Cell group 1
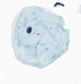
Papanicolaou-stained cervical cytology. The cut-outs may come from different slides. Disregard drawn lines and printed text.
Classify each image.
Interpretation: superficial squamous cell(s).
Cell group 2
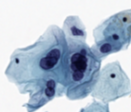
Interpretation: low-grade squamous intraepithelial lesion (LSIL).
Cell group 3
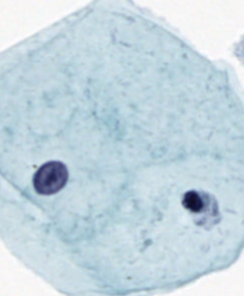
Seen here: intermediate squamous cell(s) (category: normal cellular component).
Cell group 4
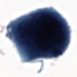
This shows HSV-infected cell(s).
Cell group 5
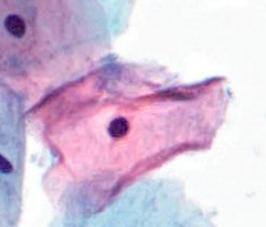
Superficial squamous cell(s). Category: normal cellular component.